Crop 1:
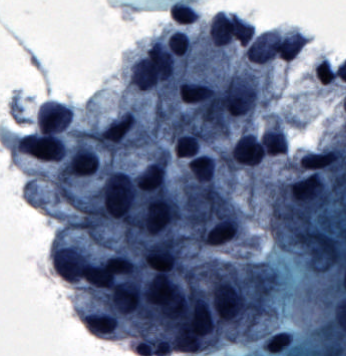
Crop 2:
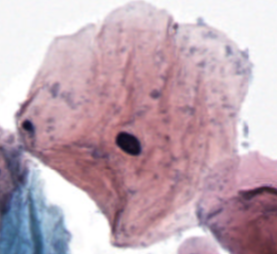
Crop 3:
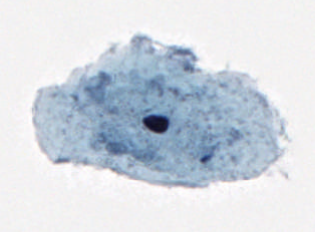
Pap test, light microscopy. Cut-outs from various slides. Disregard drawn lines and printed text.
Crop 1: endocervical cell(s)
Crop 2: superficial squamous cell(s)
Crop 3: superficial squamous cell(s)